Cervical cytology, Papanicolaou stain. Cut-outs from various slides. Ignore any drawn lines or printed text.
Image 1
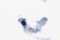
Interpretation: neutrophil(s).
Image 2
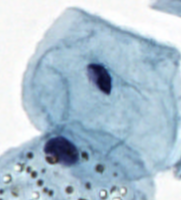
Superficial squamous cell(s). Category: normal cellular component.
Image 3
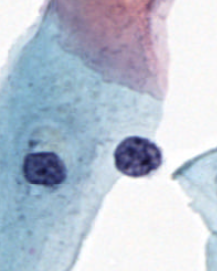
Interpretation: intermediate squamous cell(s).
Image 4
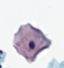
Seen here: superficial squamous cell(s) (category: normal cellular component).